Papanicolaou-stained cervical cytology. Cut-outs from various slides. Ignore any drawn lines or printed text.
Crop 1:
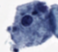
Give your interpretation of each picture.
Interpretation: atypical squamous cells of undetermined significance (ASC-US).
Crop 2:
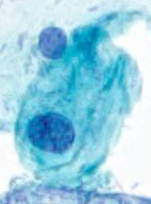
Read as low-grade squamous intraepithelial lesion (LSIL).